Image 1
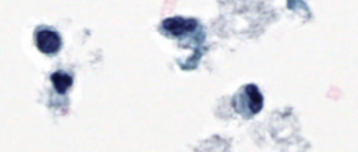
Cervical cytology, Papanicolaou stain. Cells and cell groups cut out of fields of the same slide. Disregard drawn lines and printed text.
Finding: polymorphonuclear neutrophil(s)
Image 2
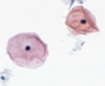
Finding: superficial squamous cell(s)
Category: normal cellular component
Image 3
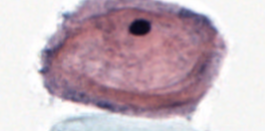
Finding: superficial squamous cell(s)
Category: normal cellular component
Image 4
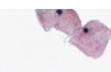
Finding: superficial squamous cell(s)
Category: normal cellular component
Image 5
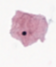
Finding: superficial squamous cell(s)
Category: normal cellular component
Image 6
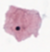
Finding: superficial squamous cell(s)
Category: normal cellular component